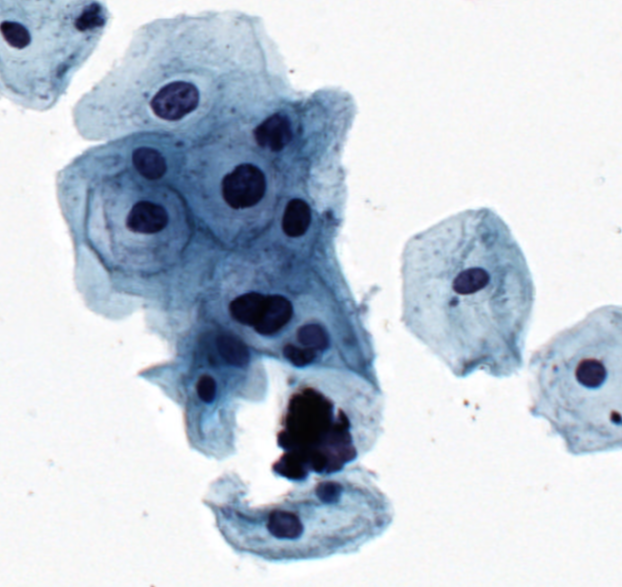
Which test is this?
Cervical Pap test under the microscope.
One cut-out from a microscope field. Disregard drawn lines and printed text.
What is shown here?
This shows ASC-US.